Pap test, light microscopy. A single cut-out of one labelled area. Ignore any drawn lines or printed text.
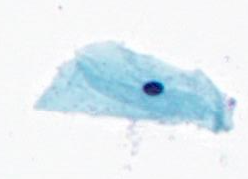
This shows superficial squamous cell(s).